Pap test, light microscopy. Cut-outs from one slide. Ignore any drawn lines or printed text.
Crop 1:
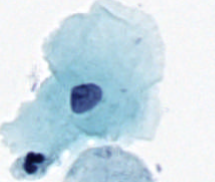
Finding: intermediate squamous cell(s)
Category: normal cellular component
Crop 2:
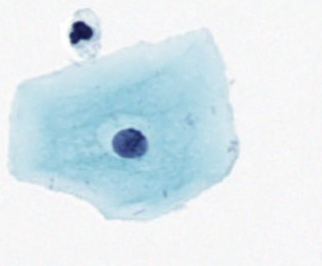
Finding: intermediate squamous cell(s)
Category: normal cellular component
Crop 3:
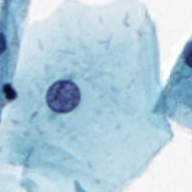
Finding: intermediate squamous cell(s)
Category: normal cellular component